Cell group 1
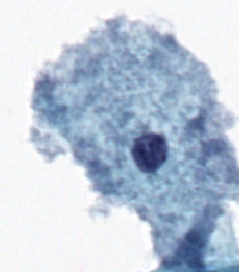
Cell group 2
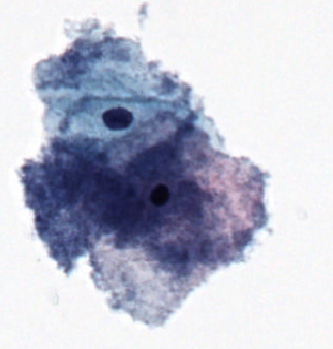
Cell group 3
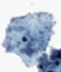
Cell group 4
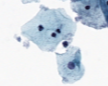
Papanicolaou-stained cervical cytology.
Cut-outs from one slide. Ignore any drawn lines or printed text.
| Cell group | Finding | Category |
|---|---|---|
| 1 | Gardnerella vaginalis (shift in flora suggestive of bacterial vaginosis) | organism |
| 2 | Gardnerella vaginalis (shift in flora suggestive of bacterial vaginosis) | organism |
| 3 | Gardnerella vaginalis (shift in flora suggestive of bacterial vaginosis) | organism |
| 4 | intermediate squamous cell(s) | normal cellular component |